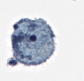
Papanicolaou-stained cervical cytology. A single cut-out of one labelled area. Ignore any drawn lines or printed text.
{"finding": "Gardnerella vaginalis", "category": "organism"}